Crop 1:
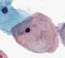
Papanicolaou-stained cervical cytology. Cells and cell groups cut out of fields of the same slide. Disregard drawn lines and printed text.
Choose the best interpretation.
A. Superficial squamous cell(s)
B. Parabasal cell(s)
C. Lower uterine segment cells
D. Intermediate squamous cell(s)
A. Superficial squamous cell(s)
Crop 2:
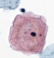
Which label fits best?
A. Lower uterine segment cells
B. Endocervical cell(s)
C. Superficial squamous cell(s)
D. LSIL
C. Superficial squamous cell(s)
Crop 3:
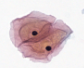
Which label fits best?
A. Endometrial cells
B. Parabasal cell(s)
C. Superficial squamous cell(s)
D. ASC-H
C. Superficial squamous cell(s)